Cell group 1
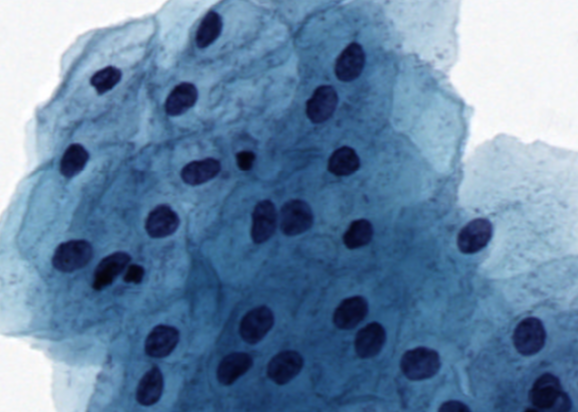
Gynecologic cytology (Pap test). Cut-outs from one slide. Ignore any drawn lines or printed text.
{"finding": "intermediate squamous cell(s)", "category": "normal cellular component"}
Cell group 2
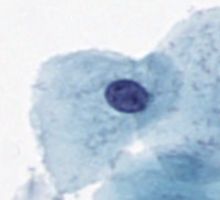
{"finding": "intermediate squamous cell(s)", "category": "normal cellular component"}
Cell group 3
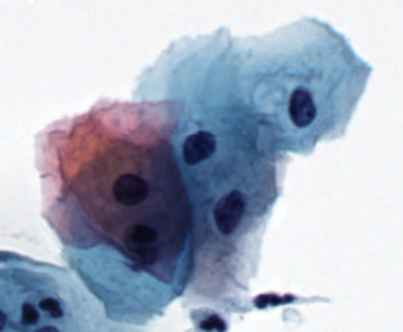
{"finding": "intermediate squamous cell(s)", "category": "normal cellular component"}